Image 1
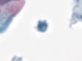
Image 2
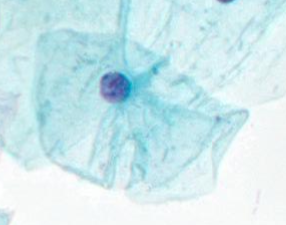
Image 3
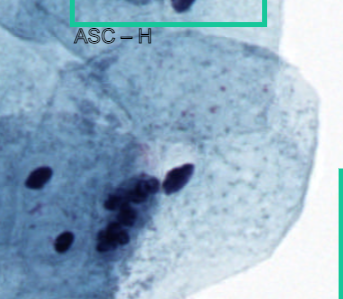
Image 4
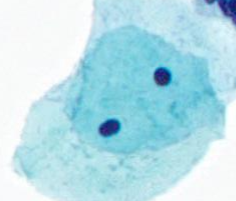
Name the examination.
Pap test, light microscopy.
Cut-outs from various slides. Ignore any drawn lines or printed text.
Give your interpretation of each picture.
Image 1: Trichomonas vaginalis
Image 2: intermediate squamous cell(s)
Image 3: superficial squamous cell(s)
Image 4: superficial squamous cell(s)